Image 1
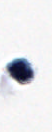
Papanicolaou-stained cervical cytology.
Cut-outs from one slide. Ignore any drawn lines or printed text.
Interpretation: lymphocyte(s).
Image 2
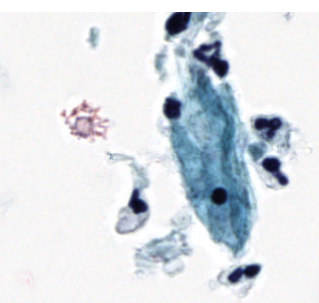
Seen here: intermediate squamous cell(s) (category: normal cellular component).
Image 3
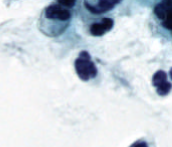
Interpretation: neutrophil(s).
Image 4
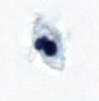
This shows neutrophil(s).
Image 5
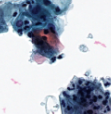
The finding here is superficial squamous cell(s).
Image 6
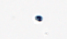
This shows neutrophil(s).